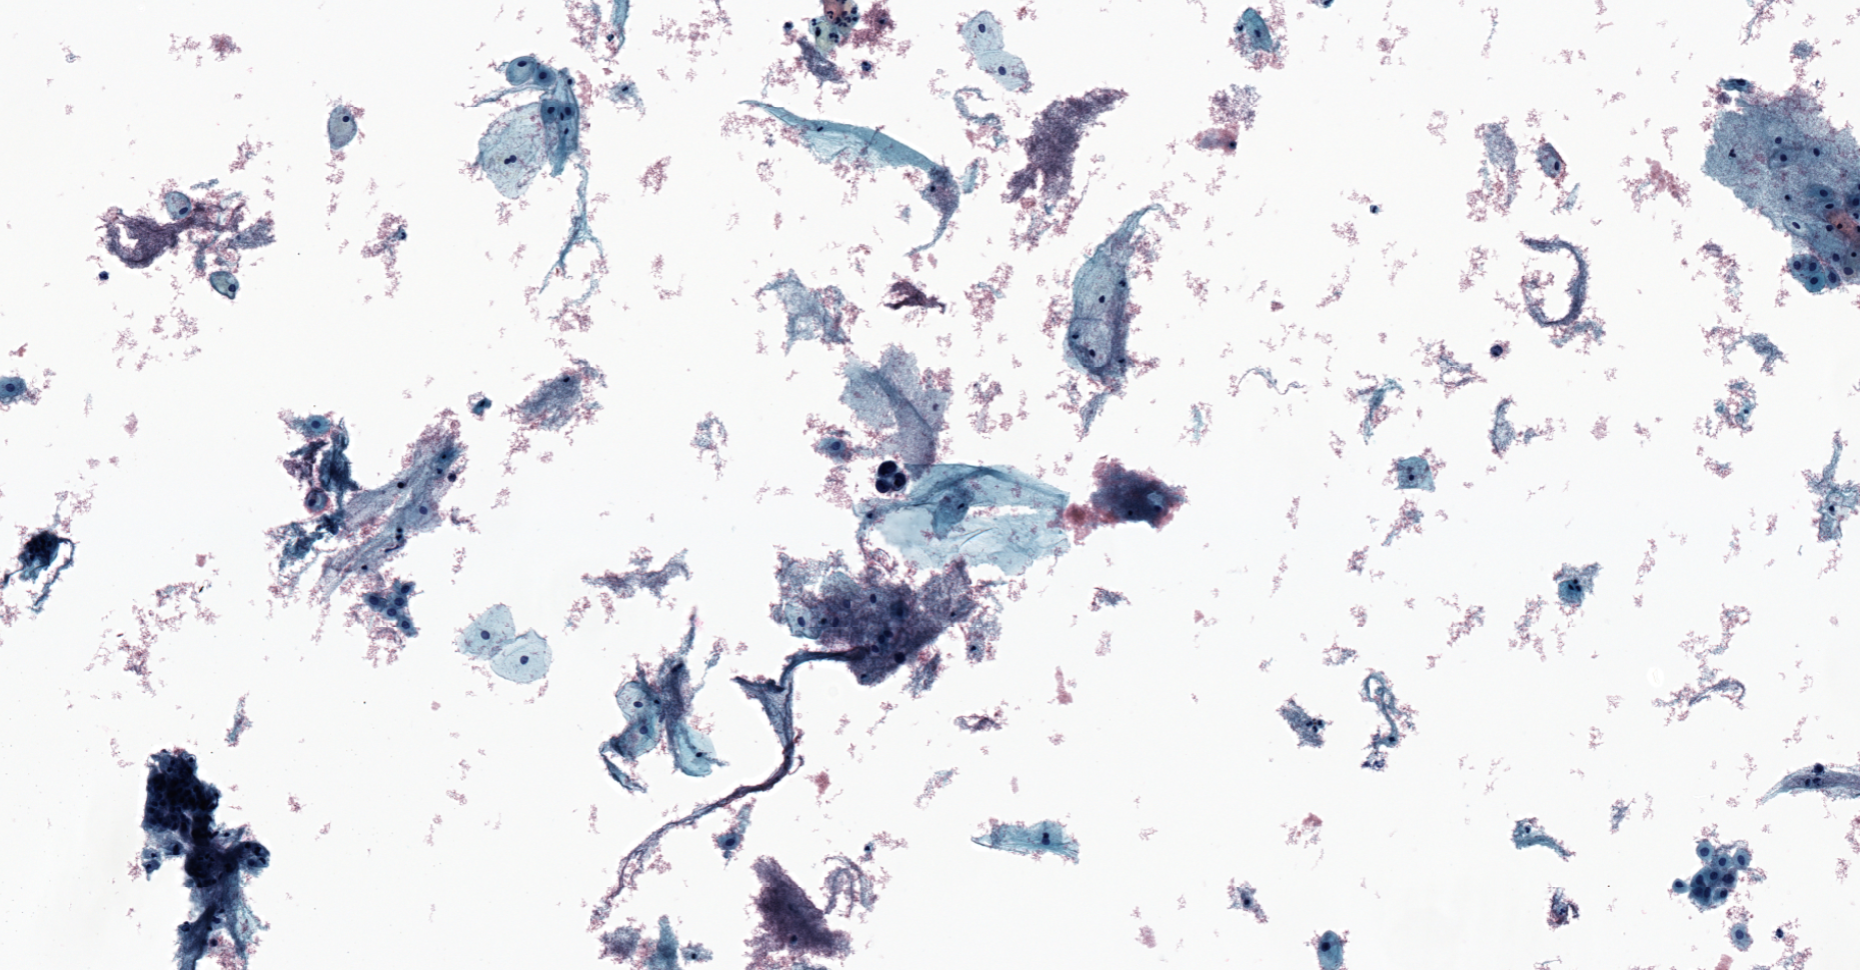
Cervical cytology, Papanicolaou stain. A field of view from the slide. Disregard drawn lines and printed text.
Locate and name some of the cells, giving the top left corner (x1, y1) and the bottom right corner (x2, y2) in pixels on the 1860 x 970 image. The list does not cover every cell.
- x1=2, y1=375, x2=59, y2=445: squamous metaplasia
- x1=351, y1=565, x2=441, y2=657: squamous metaplasia
- x1=488, y1=44, x2=591, y2=140: squamous metaplasia
- x1=841, y1=439, x2=951, y2=540: endocervical adenocarcinoma
- x1=1543, y1=556, x2=1622, y2=612: squamous metaplasia
- x1=1648, y1=801, x2=1796, y2=961: squamous metaplasia
- x1=1770, y1=208, x2=1860, y2=312: squamous metaplasia